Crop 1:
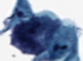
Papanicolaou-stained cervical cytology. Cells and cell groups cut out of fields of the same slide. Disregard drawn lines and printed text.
Interpretation: shift in flora suggestive of bacterial vaginosis.
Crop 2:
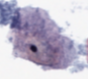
This shows shift in flora suggestive of bacterial vaginosis.
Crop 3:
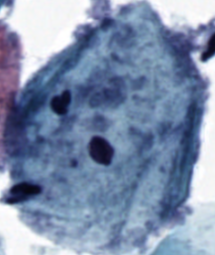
This shows shift in flora suggestive of bacterial vaginosis.
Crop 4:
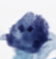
The finding here is shift in flora suggestive of bacterial vaginosis.
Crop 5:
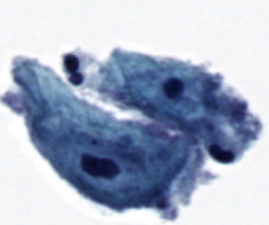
Seen here: shift in flora suggestive of bacterial vaginosis (category: organism).
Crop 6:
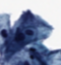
Read as shift in flora suggestive of bacterial vaginosis.
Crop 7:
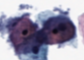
Shift in flora suggestive of bacterial vaginosis. Category: organism.